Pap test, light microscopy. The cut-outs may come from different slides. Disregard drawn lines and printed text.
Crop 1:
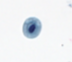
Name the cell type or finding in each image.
Squamous metaplasia.
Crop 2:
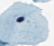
Read as superficial squamous cell(s).
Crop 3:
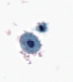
Seen here: basal cell(s) (category: normal cellular component).
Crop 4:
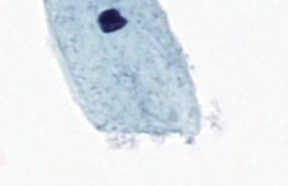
Seen here: superficial squamous cell(s) (category: normal cellular component).
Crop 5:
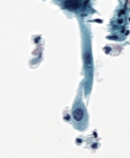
Seen here: squamous metaplasia (category: non-neoplastic finding).